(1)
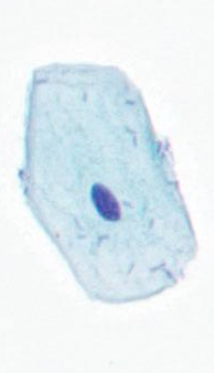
Cervical cytology, Papanicolaou stain.
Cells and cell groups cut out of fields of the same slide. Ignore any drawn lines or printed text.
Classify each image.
This shows intermediate squamous cell(s).
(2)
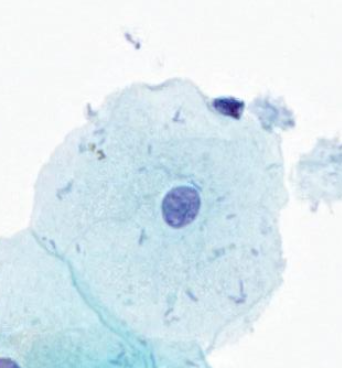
The finding here is intermediate squamous cell(s).
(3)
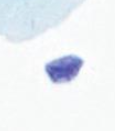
Interpretation: lymphocyte(s).
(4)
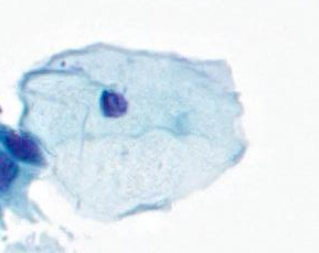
Intermediate squamous cell(s).